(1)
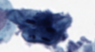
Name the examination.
Pap test, light microscopy.
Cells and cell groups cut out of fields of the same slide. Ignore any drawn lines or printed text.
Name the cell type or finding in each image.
This shows Gardnerella vaginalis (shift in flora suggestive of bacterial vaginosis).
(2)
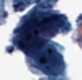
Read as Gardnerella vaginalis (shift in flora suggestive of bacterial vaginosis).
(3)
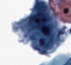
Interpretation: Gardnerella vaginalis (shift in flora suggestive of bacterial vaginosis).
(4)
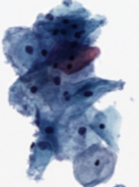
Read as Gardnerella vaginalis (shift in flora suggestive of bacterial vaginosis).